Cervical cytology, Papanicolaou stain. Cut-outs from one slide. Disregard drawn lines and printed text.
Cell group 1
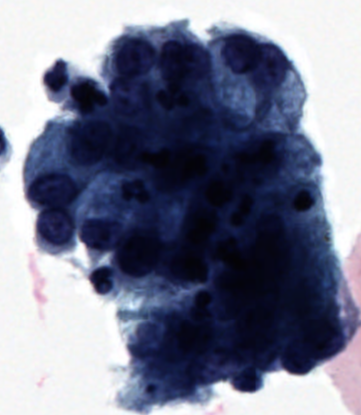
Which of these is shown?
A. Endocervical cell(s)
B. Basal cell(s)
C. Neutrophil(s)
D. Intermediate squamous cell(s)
A. Endocervical cell(s)
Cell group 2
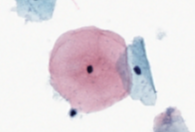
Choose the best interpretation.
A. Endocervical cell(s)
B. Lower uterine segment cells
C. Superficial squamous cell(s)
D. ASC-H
C. Superficial squamous cell(s)